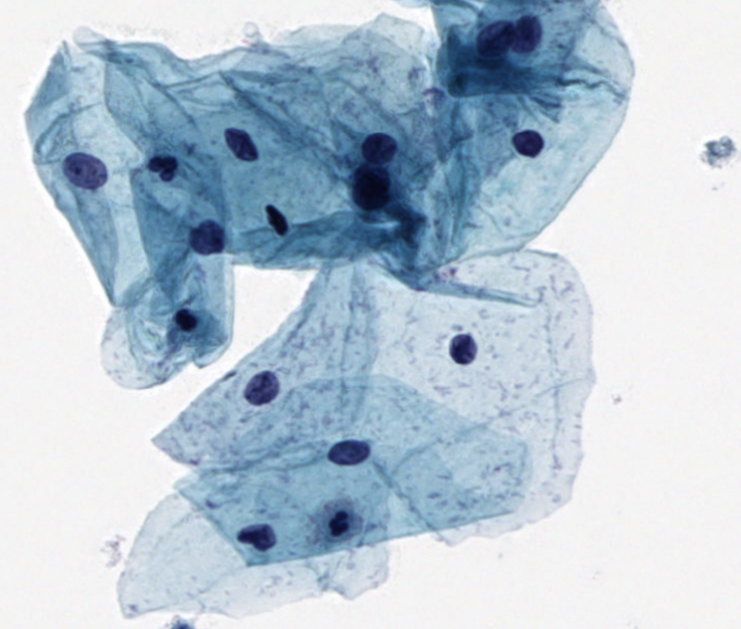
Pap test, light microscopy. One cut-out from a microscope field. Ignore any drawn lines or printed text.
Seen here: intermediate squamous cell(s) (category: normal cellular component).